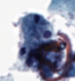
Papanicolaou-stained cervical cytology.
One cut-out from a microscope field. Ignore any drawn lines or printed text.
Finding: shift in flora suggestive of bacterial vaginosis
Category: organism